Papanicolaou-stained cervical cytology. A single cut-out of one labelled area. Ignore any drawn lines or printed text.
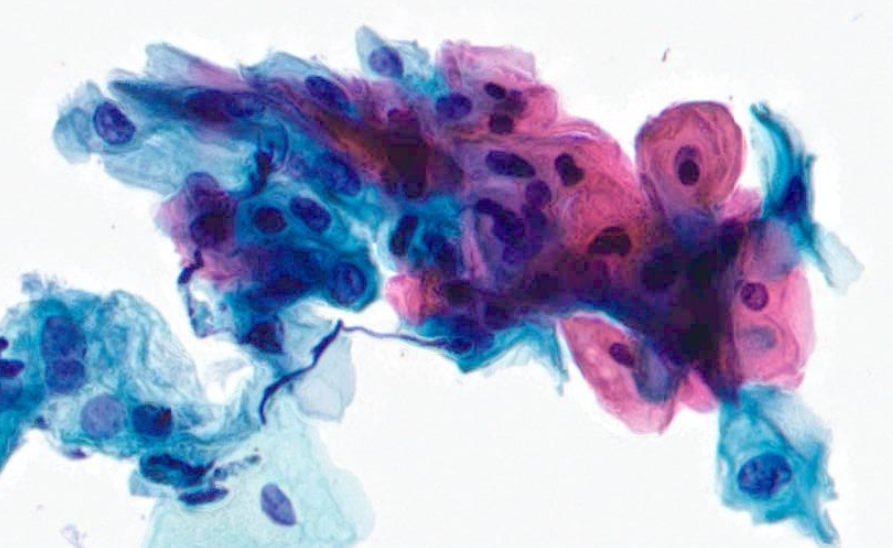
Superficial squamous cell(s).